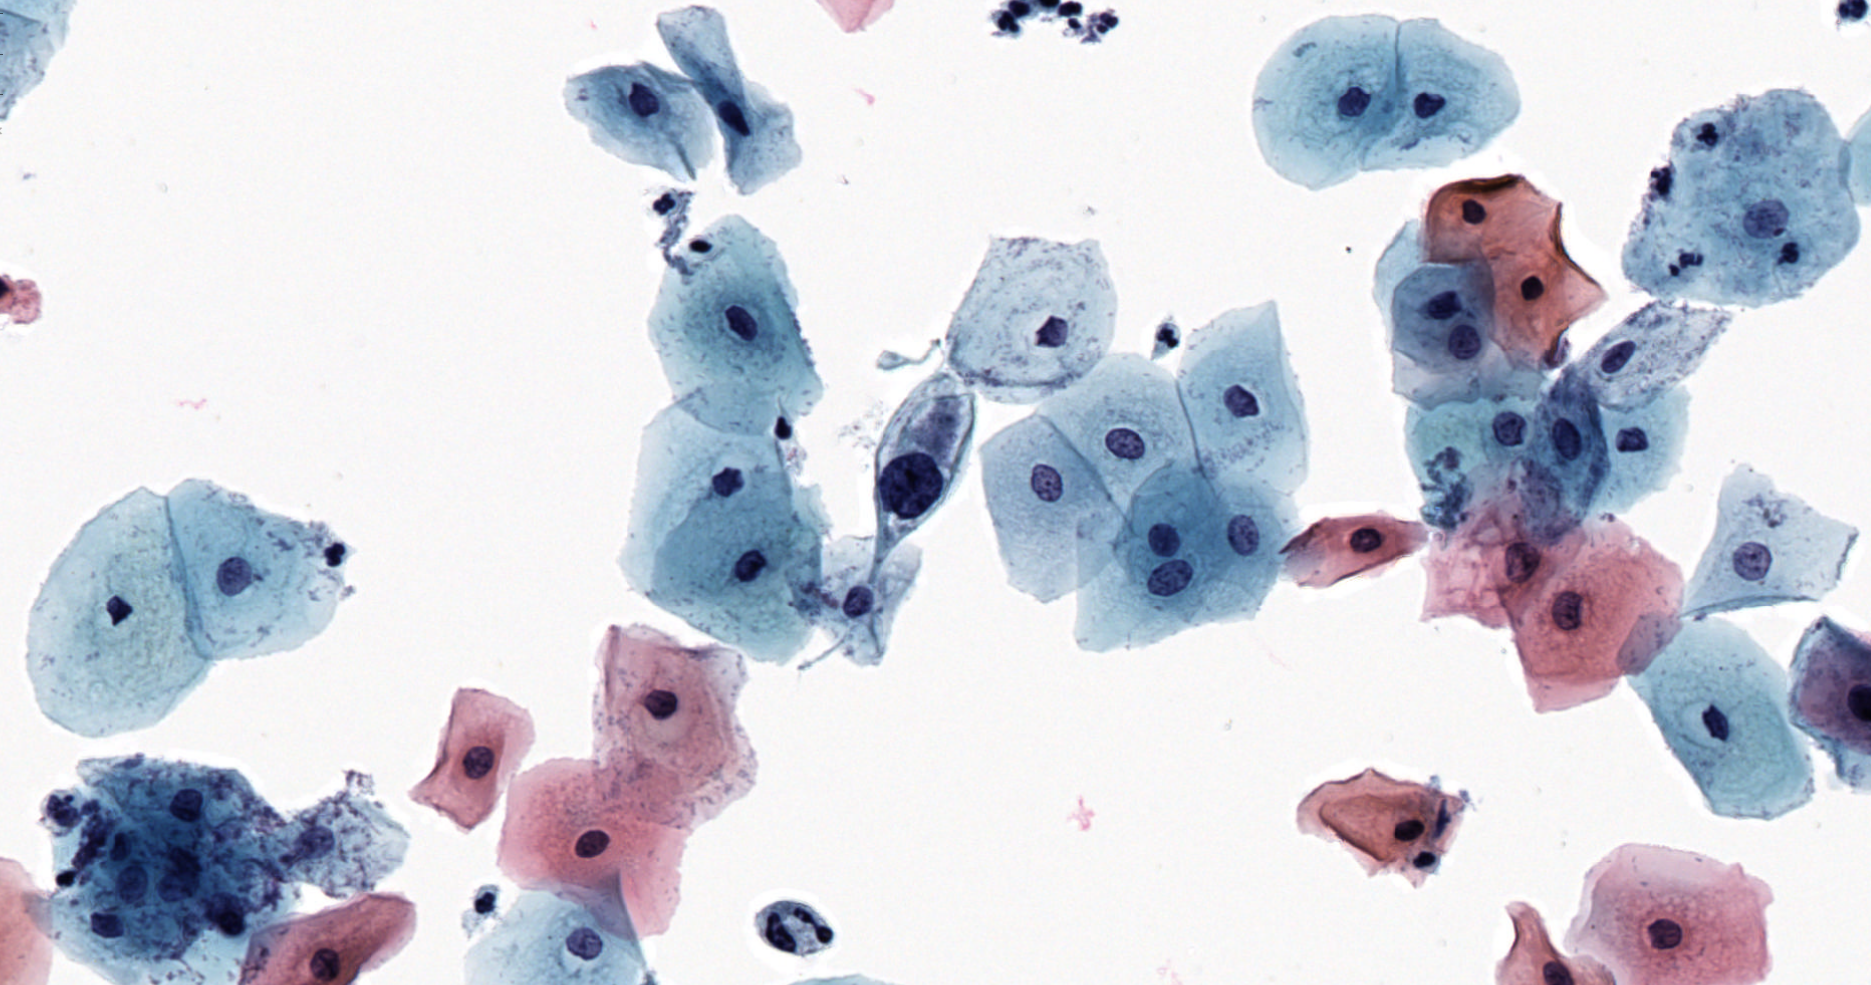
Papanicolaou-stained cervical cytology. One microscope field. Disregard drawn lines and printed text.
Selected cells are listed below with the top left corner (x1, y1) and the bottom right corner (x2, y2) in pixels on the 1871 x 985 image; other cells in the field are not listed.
1. Superficial squamous cell(s): x1=3, y1=451, x2=239, y2=741
2. Superficial squamous cell(s): x1=394, y1=609, x2=769, y2=943
3. High-grade squamous intraepithelial lesion (HSIL): x1=833, y1=344, x2=1000, y2=609
4. Atypical squamous cells of undetermined significance (ASC-US): x1=1267, y1=693, x2=1492, y2=914
5. Atypical squamous cells of undetermined significance (ASC-US): x1=1424, y1=159, x2=1614, y2=362